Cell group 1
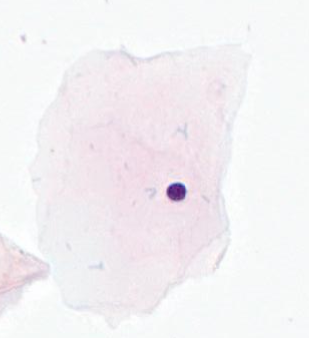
Cervical Pap test under the microscope.
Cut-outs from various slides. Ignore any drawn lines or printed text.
{"finding": "superficial squamous cell(s)", "category": "normal cellular component"}
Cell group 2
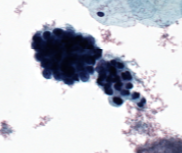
{"finding": "endocervical adenocarcinoma", "category": "epithelial cell abnormality, glandular"}
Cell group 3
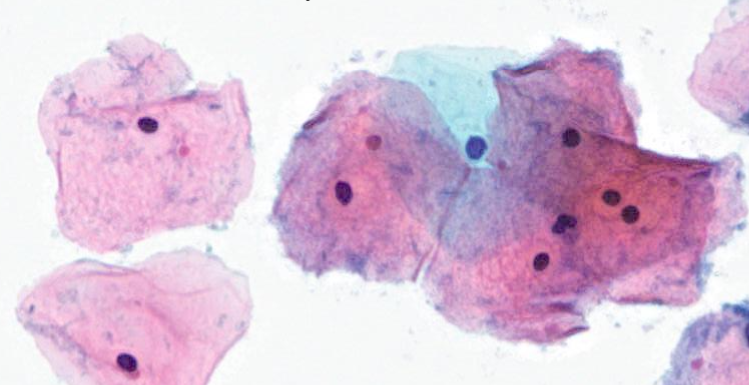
{"finding": "superficial squamous cell(s)", "category": "normal cellular component"}